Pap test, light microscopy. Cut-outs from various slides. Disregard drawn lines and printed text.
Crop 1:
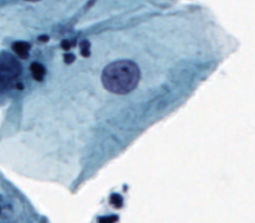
The finding here is intermediate squamous cell(s).
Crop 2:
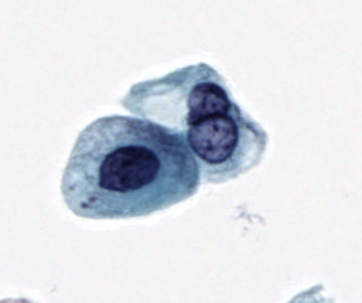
ASC-H.
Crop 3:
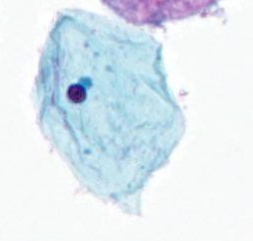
The finding here is superficial squamous cell(s).
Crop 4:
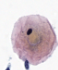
Superficial squamous cell(s).
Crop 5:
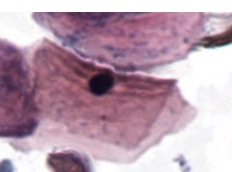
Superficial squamous cell(s).